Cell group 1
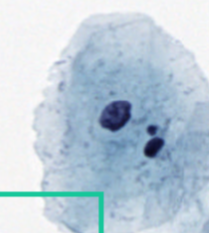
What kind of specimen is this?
Cervical cytology, Papanicolaou stain.
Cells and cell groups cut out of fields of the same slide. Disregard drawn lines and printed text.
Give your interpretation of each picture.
Interpretation: intermediate squamous cell(s).
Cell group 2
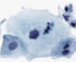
The finding here is intermediate squamous cell(s).
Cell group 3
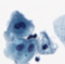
Interpretation: intermediate squamous cell(s).
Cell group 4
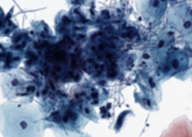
Candida spp.